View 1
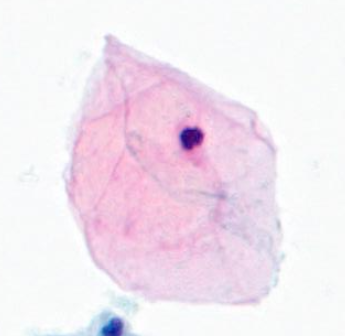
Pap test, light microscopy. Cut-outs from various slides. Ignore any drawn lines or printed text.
Superficial squamous cell(s). Category: normal cellular component.
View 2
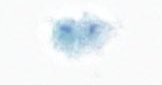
This shows Trichomonas vaginalis.
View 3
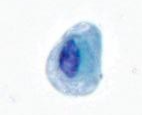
The finding here is parabasal cell(s).
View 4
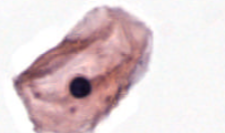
Read as superficial squamous cell(s).
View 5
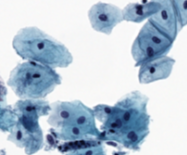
The finding here is intermediate squamous cell(s).
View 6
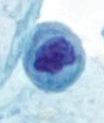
High-grade squamous intraepithelial lesion (HSIL).